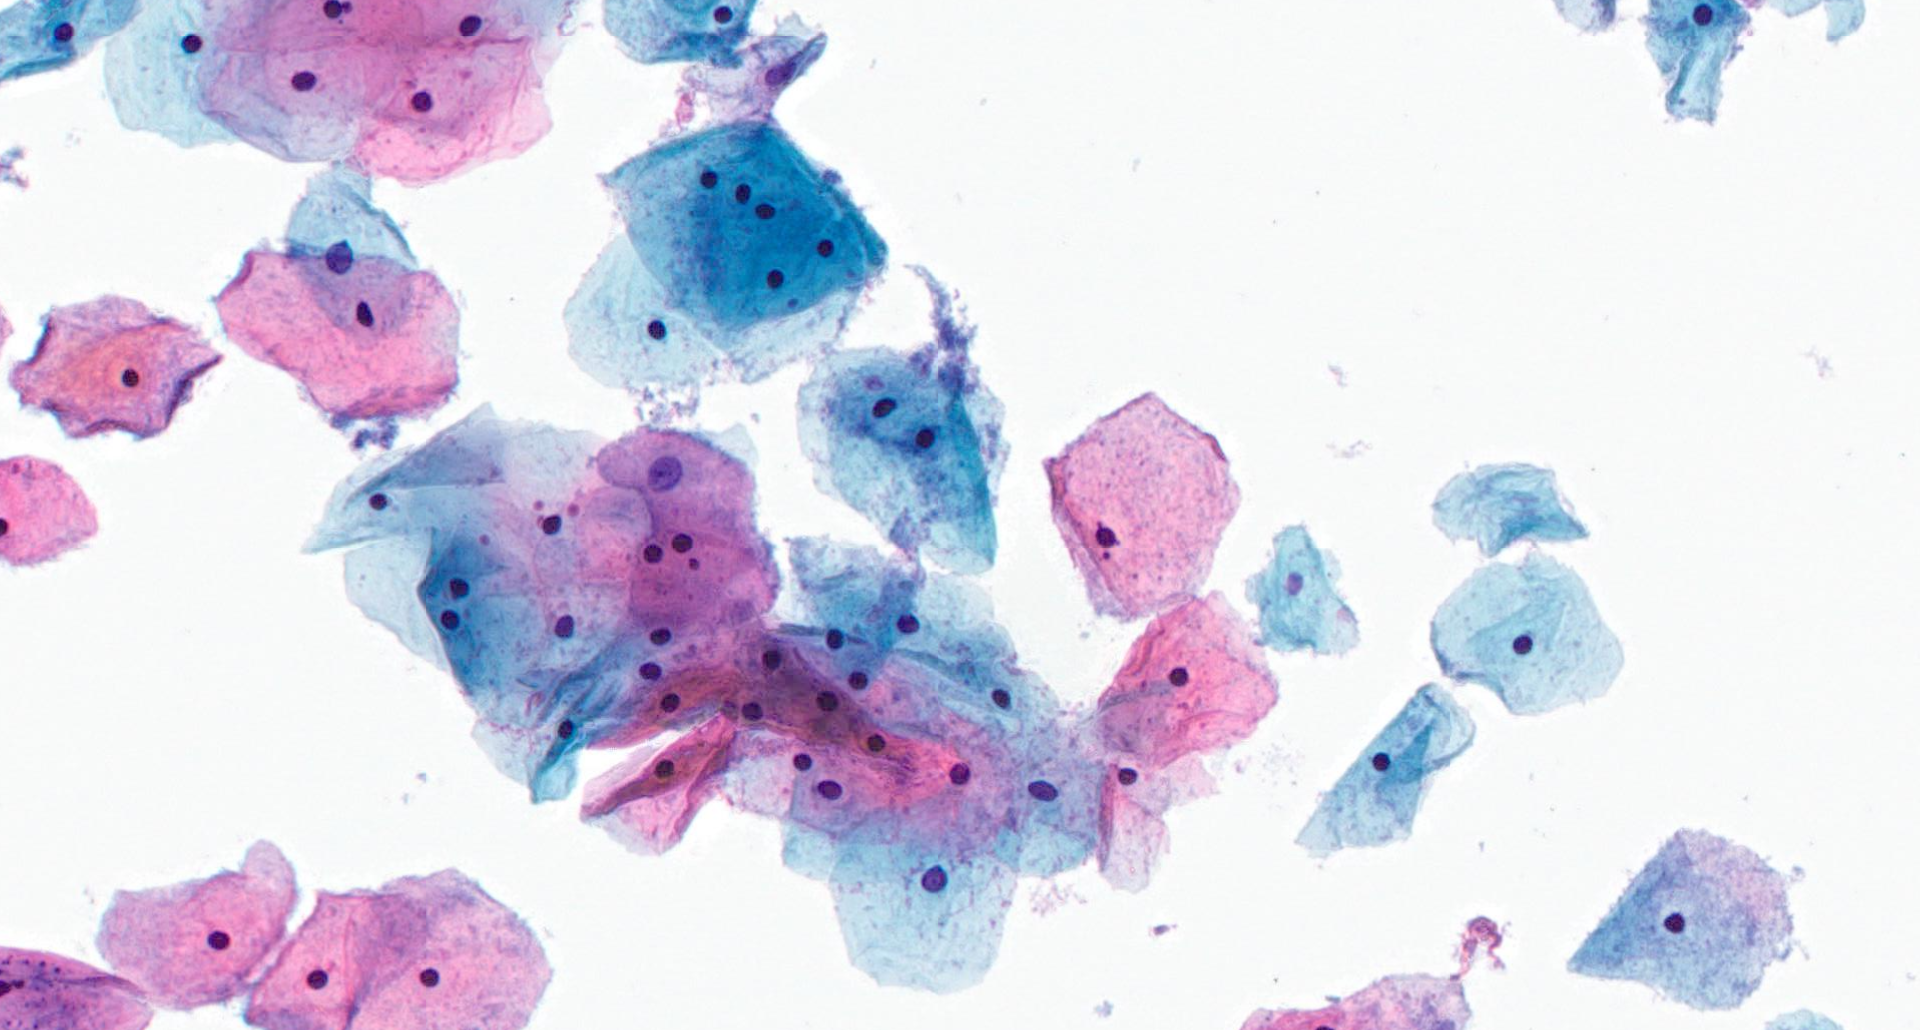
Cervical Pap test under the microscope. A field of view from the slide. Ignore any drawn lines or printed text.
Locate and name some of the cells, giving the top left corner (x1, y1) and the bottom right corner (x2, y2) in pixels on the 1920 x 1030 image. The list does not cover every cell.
Superficial squamous cell(s) at x1=8, y1=279, x2=260, y2=465
Superficial squamous cell(s) at x1=94, y1=822, x2=320, y2=1020
Superficial squamous cell(s) at x1=1029, y1=386, x2=1246, y2=637
Superficial squamous cell(s) at x1=1415, y1=543, x2=1644, y2=728
Shift in flora suggestive of bacterial vaginosis at x1=1554, y1=801, x2=1808, y2=1022